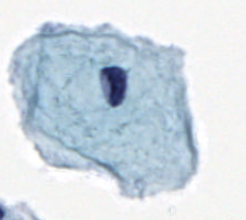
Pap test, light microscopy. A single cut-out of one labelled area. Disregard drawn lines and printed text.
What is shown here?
Interpretation: intermediate squamous cell(s).